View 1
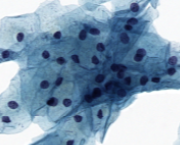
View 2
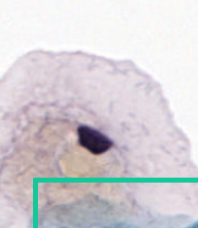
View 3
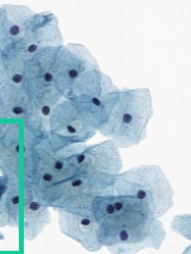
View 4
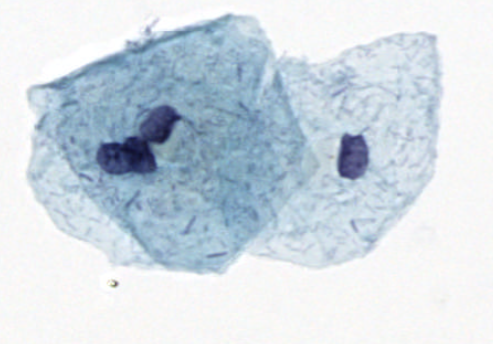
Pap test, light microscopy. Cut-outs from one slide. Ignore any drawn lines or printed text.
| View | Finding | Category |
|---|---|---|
| 1 | intermediate squamous cell(s) | normal cellular component |
| 2 | superficial squamous cell(s) | normal cellular component |
| 3 | intermediate squamous cell(s) | normal cellular component |
| 4 | intermediate squamous cell(s) | normal cellular component |